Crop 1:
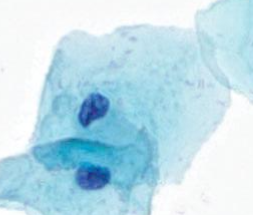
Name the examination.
Gynecologic cytology (Pap test).
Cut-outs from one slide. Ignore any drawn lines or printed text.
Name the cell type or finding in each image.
Intermediate squamous cell(s).
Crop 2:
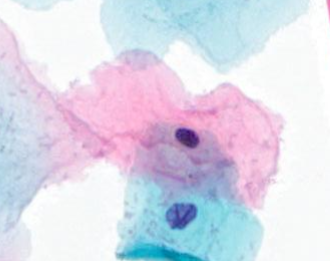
Read as superficial squamous cell(s).
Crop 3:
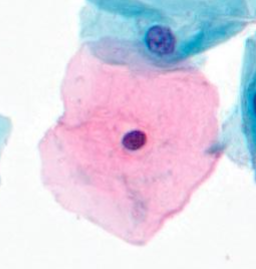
The finding here is superficial squamous cell(s).
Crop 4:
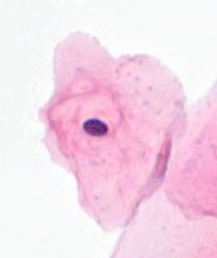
Superficial squamous cell(s). Category: normal cellular component.
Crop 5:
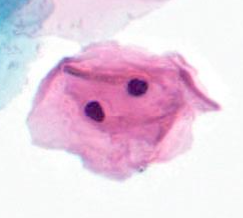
Seen here: superficial squamous cell(s) (category: normal cellular component).